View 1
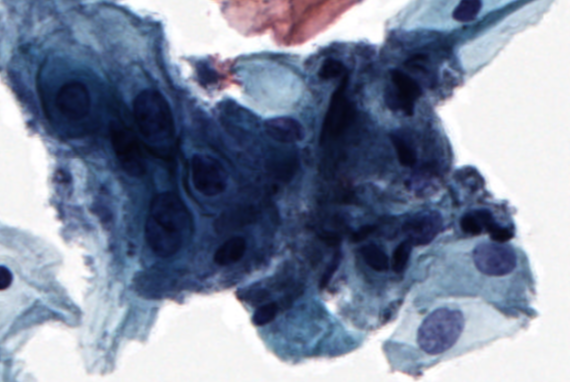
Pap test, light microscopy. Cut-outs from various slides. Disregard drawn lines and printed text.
Finding: atypical squamous cells of undetermined significance (ASC-US)
Category: epithelial cell abnormality, squamous
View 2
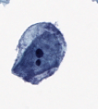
Finding: shift in flora suggestive of bacterial vaginosis
Category: organism
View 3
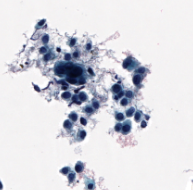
Finding: high-grade squamous intraepithelial lesion (HSIL)
Category: epithelial cell abnormality, squamous
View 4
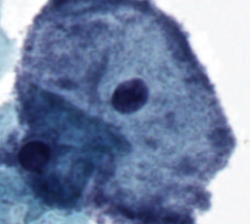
Finding: shift in flora suggestive of bacterial vaginosis
Category: organism
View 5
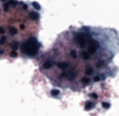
Finding: shift in flora suggestive of bacterial vaginosis
Category: organism